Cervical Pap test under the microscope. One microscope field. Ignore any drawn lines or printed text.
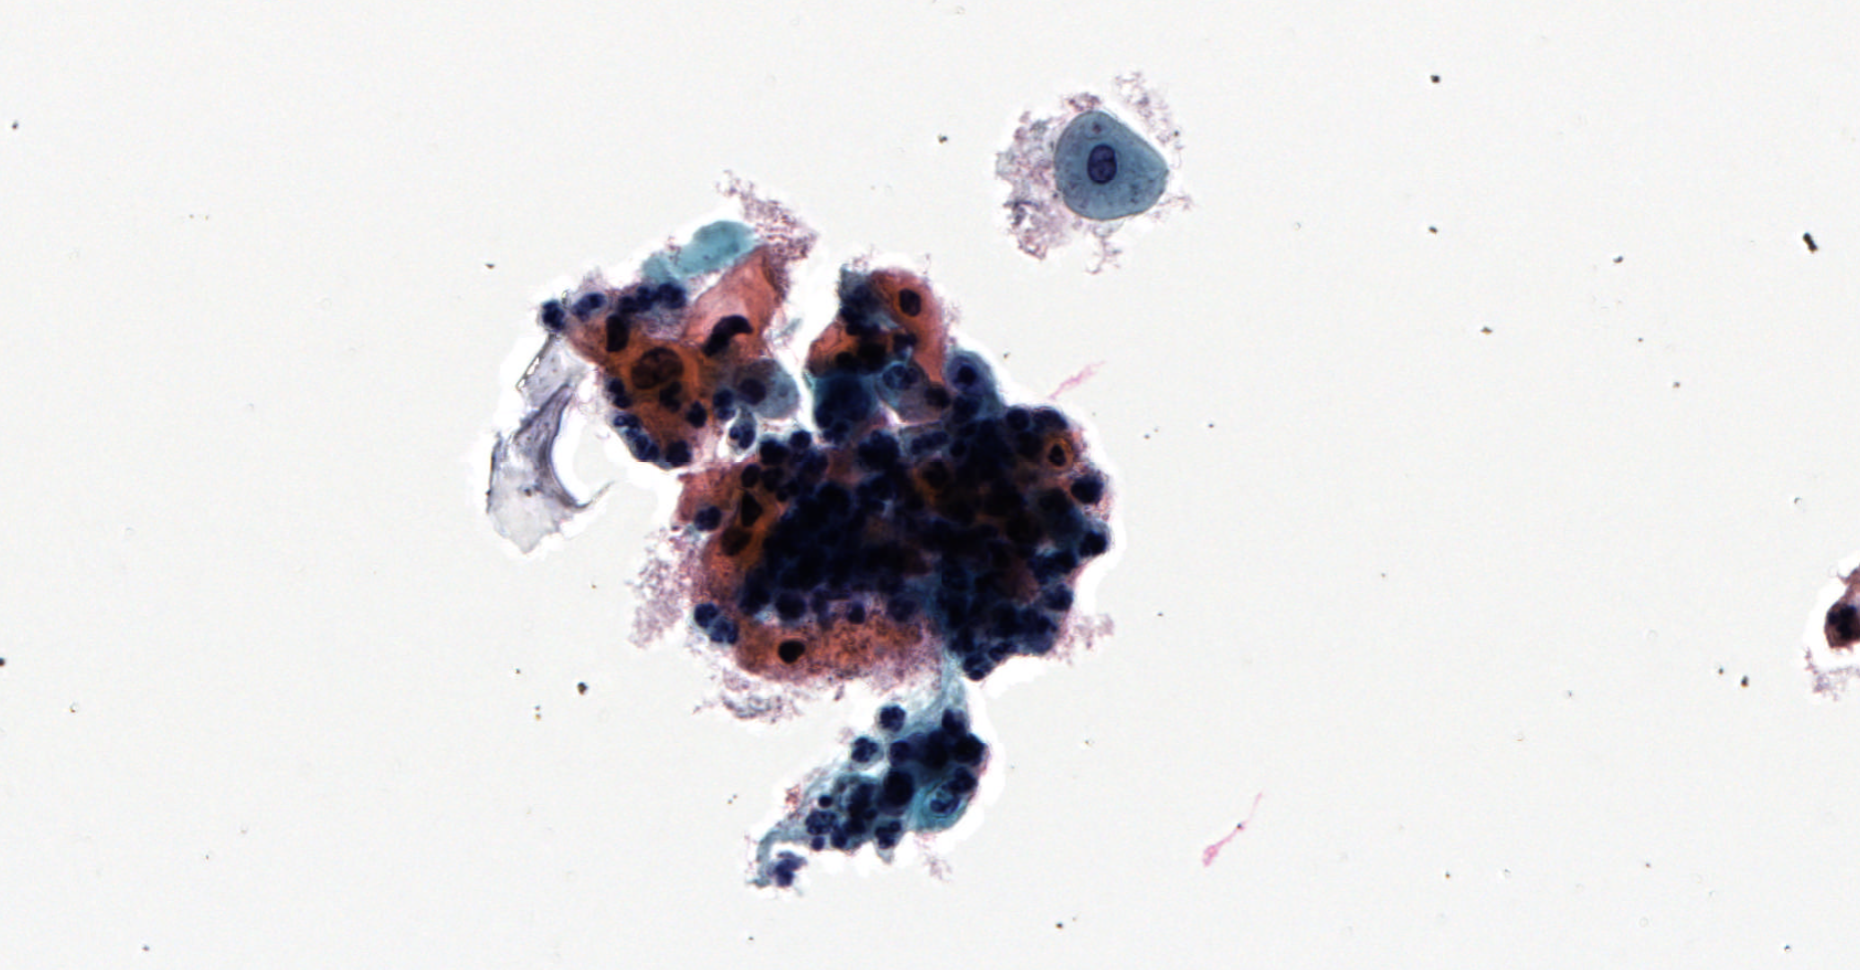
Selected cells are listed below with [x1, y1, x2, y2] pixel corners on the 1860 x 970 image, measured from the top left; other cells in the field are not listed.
Atypical squamous cells, cannot exclude HSIL (ASC-H) at [717, 633, 1059, 914]